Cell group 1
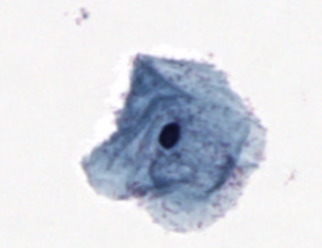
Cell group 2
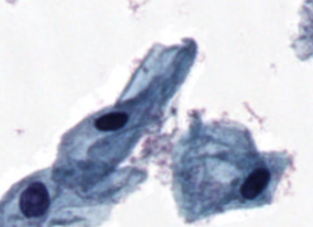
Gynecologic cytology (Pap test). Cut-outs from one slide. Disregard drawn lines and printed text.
Cell group 1: superficial squamous cell(s)
Cell group 2: intermediate squamous cell(s)